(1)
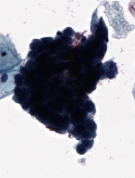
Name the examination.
Cervical cytology, Papanicolaou stain.
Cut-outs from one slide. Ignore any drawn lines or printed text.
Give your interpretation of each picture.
The finding here is endometrial cells.
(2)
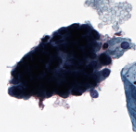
Read as atypical glandular cells, NOS.
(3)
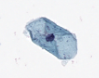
The finding here is intermediate squamous cell(s).
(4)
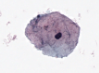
Superficial squamous cell(s). Category: normal cellular component.